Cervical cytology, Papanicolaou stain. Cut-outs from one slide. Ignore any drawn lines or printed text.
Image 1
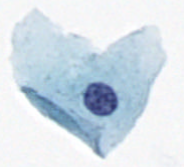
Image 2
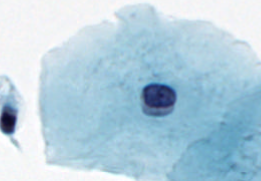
Image 1: intermediate squamous cell(s)
Image 2: intermediate squamous cell(s)